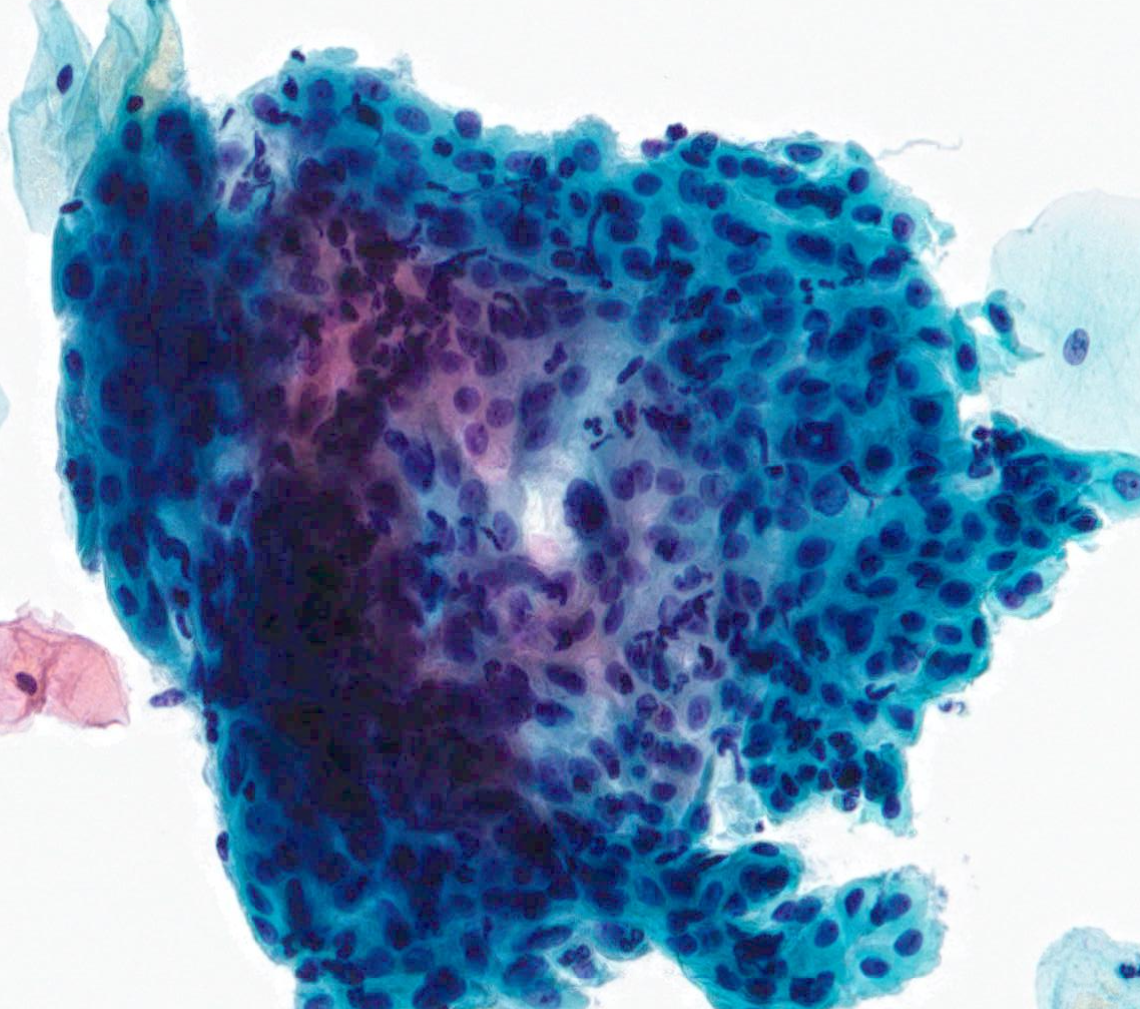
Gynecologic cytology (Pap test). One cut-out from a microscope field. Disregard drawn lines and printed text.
{"finding": "squamous metaplasia", "category": "non-neoplastic finding"}